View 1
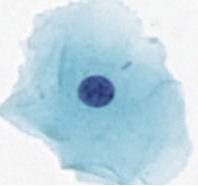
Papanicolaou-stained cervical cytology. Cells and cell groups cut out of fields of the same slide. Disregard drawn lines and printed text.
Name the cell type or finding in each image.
Interpretation: intermediate squamous cell(s).
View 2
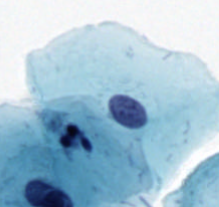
Intermediate squamous cell(s).
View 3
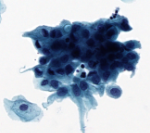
The finding here is parabasal cell(s).
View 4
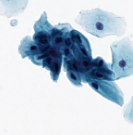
The finding here is parabasal cell(s).
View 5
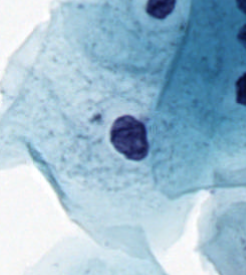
The finding here is intermediate squamous cell(s).
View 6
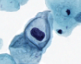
Read as squamous cell(s) with repair.